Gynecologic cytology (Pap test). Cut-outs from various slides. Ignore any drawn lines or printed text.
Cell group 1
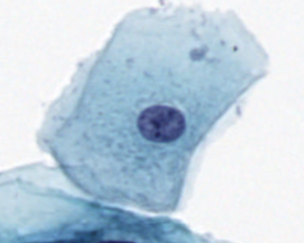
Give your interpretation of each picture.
Interpretation: intermediate squamous cell(s).
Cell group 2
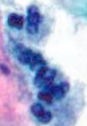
The finding here is polymorphonuclear neutrophil(s).
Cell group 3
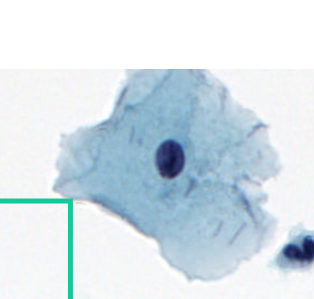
Read as intermediate squamous cell(s).
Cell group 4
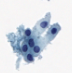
Seen here: parabasal cell(s) (category: normal cellular component).